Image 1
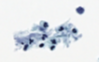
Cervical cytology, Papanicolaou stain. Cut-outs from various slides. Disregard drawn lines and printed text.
Finding: neutrophil(s)
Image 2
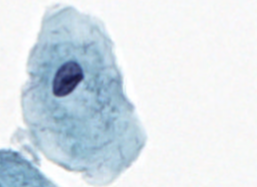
Finding: intermediate squamous cell(s)
Category: normal cellular component
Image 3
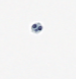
Finding: neutrophil(s)
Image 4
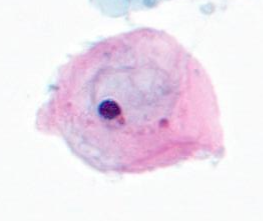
Finding: superficial squamous cell(s)
Category: normal cellular component